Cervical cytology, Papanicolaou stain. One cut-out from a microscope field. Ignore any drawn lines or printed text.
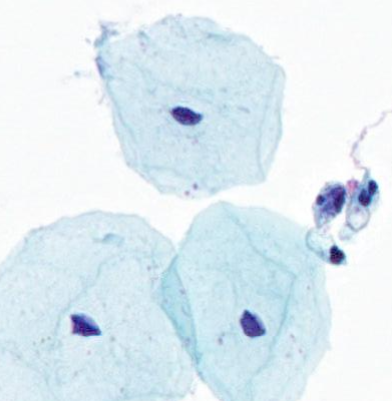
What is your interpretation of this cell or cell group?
Seen here: intermediate squamous cell(s) (category: normal cellular component).